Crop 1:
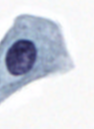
Papanicolaou-stained cervical cytology.
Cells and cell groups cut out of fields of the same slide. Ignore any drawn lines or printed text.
Finding: parabasal cell(s)
Category: normal cellular component
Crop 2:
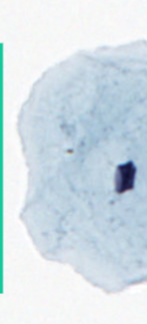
Finding: intermediate squamous cell(s)
Category: normal cellular component